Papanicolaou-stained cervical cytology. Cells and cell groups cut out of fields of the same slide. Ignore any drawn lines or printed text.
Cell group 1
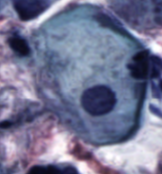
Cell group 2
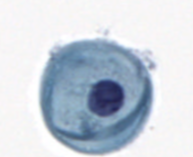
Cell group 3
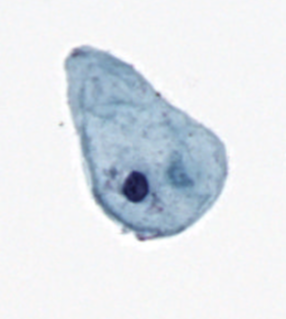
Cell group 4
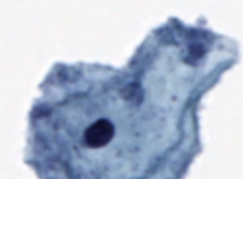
Cell group 1: ASC-US
Cell group 2: ASC-US
Cell group 3: intermediate squamous cell(s)
Cell group 4: intermediate squamous cell(s)